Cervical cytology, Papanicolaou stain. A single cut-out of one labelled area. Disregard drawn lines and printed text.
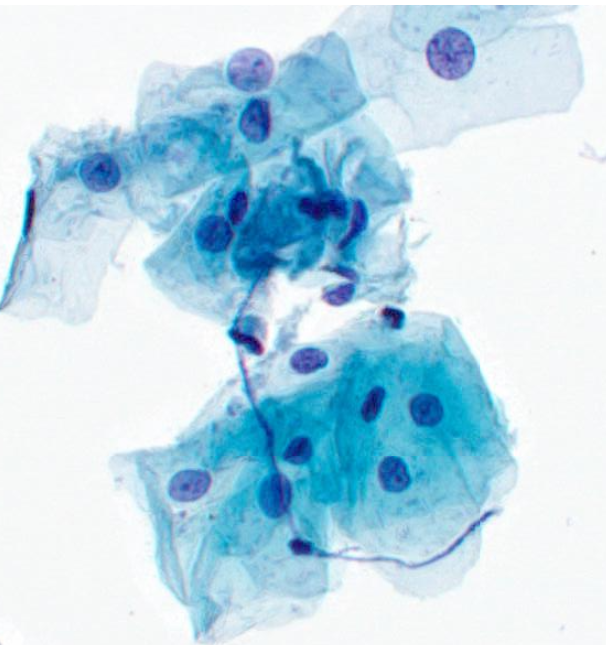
{"finding": "intermediate squamous cell(s)", "category": "normal cellular component"}